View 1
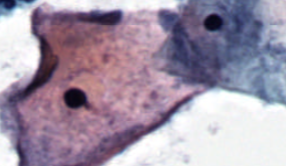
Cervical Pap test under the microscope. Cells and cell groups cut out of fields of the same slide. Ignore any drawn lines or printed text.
Superficial squamous cell(s). Category: normal cellular component.
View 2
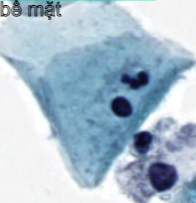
Seen here: superficial squamous cell(s) (category: normal cellular component).